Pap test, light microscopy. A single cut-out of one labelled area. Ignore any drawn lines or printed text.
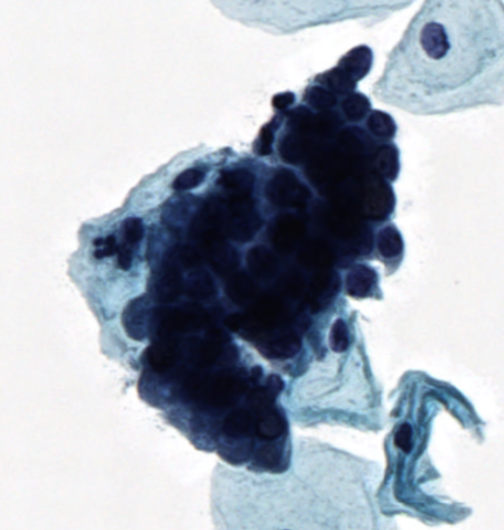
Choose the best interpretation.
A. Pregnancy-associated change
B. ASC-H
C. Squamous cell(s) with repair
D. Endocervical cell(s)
D. Endocervical cell(s)